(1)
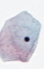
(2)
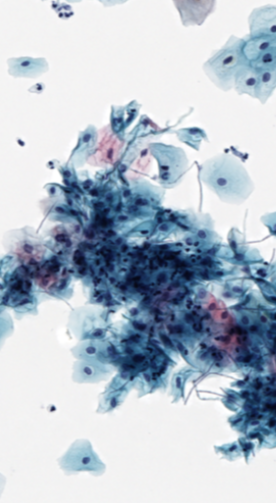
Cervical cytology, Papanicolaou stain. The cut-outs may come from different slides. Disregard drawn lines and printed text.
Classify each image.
Image 1: superficial squamous cell(s)
Image 2: fungal organisms morphologically consistent with Candida spp.